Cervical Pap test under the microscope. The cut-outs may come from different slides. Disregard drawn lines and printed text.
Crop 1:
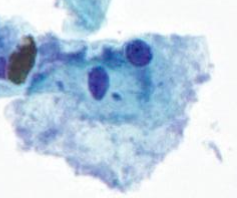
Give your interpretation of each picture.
Shift in flora suggestive of bacterial vaginosis.
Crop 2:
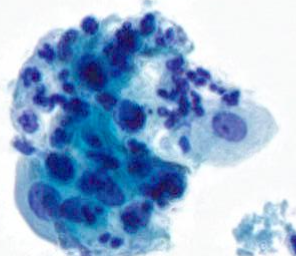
Atypical squamous cells, cannot exclude HSIL (ASC-H). Category: epithelial cell abnormality, squamous.
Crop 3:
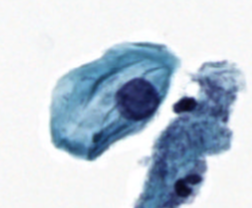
Read as atypical squamous cells of undetermined significance (ASC-US).
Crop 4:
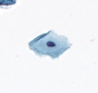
This shows intermediate squamous cell(s).
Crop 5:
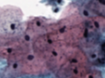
Superficial squamous cell(s). Category: normal cellular component.